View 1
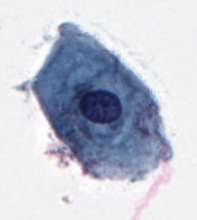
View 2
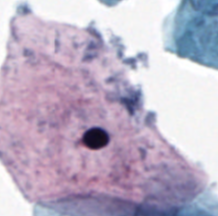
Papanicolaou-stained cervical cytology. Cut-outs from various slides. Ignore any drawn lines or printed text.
View 1: intermediate squamous cell(s)
View 2: superficial squamous cell(s)